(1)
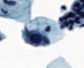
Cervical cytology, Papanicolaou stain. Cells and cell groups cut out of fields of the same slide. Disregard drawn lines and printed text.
Low-grade squamous intraepithelial lesion (LSIL). Category: epithelial cell abnormality, squamous.
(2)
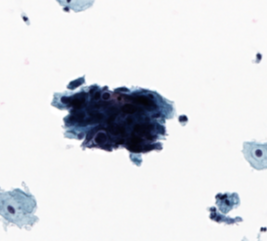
Interpretation: low-grade squamous intraepithelial lesion (LSIL).